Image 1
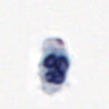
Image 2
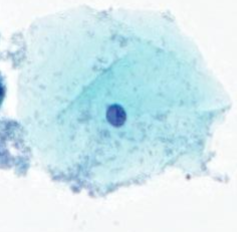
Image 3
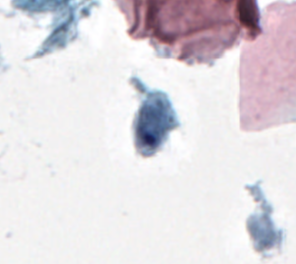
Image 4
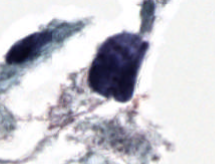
Papanicolaou-stained cervical cytology.
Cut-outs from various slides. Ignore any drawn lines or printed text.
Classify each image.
Image 1: neutrophil(s)
Image 2: intermediate squamous cell(s)
Image 3: Trichomonas vaginalis
Image 4: high-grade squamous intraepithelial lesion (HSIL)